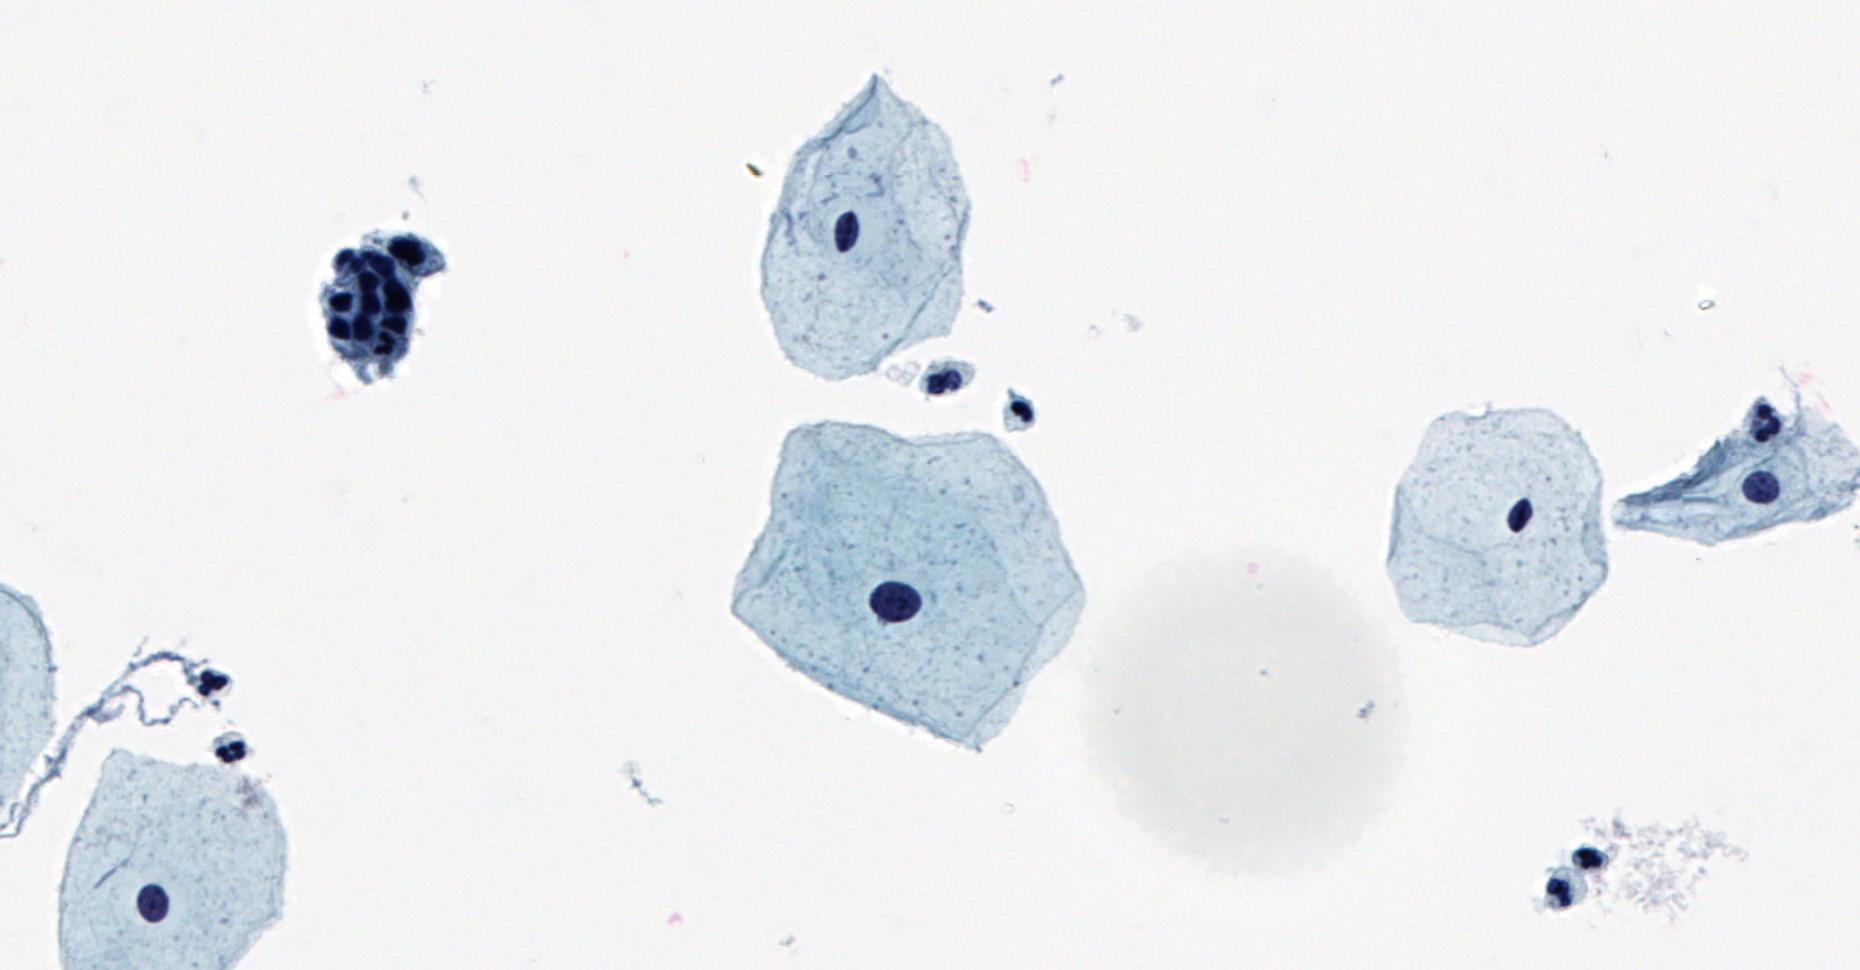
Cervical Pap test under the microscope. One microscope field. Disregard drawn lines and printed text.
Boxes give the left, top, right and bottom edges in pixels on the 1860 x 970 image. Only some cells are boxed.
- left=35, top=661, right=378, bottom=969: intermediate squamous cell(s)
- left=725, top=71, right=1099, bottom=407: intermediate squamous cell(s)
- left=736, top=427, right=1206, bottom=775: intermediate squamous cell(s)
- left=1381, top=383, right=1624, bottom=668: superficial squamous cell(s)
- left=1521, top=829, right=1678, bottom=949: polymorphonuclear neutrophil(s)
- left=1628, top=381, right=1860, bottom=635: intermediate squamous cell(s)